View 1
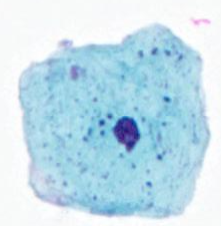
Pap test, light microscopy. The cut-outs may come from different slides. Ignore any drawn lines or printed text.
Read as intermediate squamous cell(s).
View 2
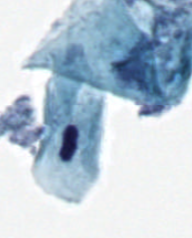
This shows intermediate squamous cell(s).
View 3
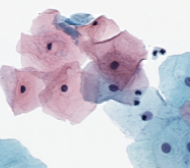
Interpretation: superficial squamous cell(s).